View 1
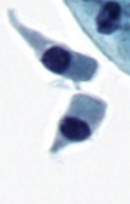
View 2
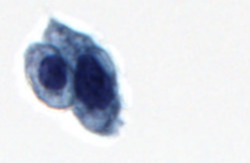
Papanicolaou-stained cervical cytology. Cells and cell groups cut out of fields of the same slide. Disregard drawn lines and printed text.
View 1: endocervical cell(s)
View 2: squamous metaplasia